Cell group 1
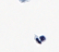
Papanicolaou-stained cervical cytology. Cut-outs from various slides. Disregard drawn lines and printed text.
This shows polymorphonuclear neutrophil(s).
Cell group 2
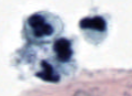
Polymorphonuclear neutrophil(s).